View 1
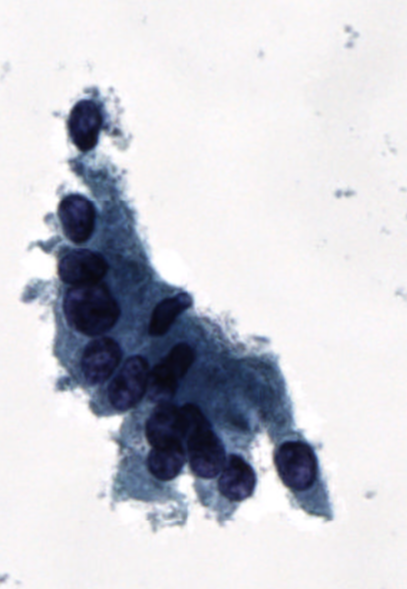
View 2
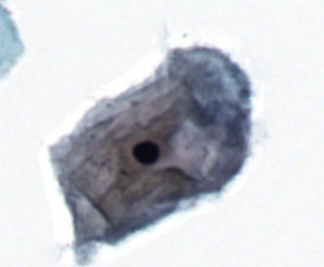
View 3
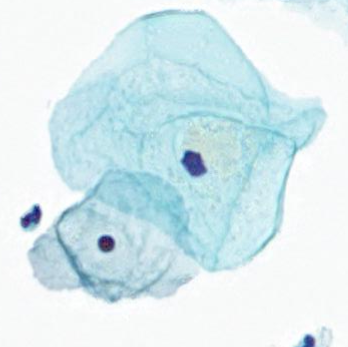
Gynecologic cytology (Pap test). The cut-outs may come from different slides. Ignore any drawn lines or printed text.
View 1: atypical endocervical cells, favor neoplastic
View 2: superficial squamous cell(s)
View 3: superficial squamous cell(s)